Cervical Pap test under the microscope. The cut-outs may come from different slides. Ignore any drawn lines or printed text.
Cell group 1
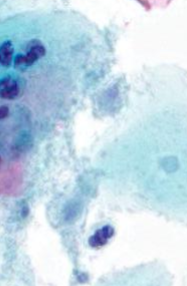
Trichomonas vaginalis.
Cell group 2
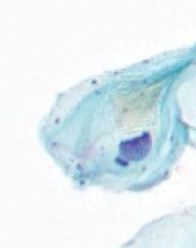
Intermediate squamous cell(s).
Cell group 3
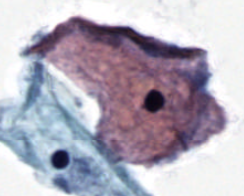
Superficial squamous cell(s). Category: normal cellular component.
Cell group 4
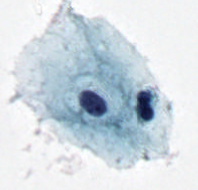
The finding here is intermediate squamous cell(s).